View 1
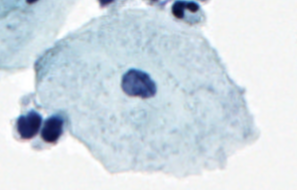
Papanicolaou-stained cervical cytology.
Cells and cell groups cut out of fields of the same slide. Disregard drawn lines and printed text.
Read as intermediate squamous cell(s).
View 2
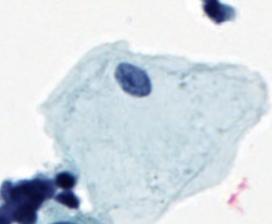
Intermediate squamous cell(s). Category: normal cellular component.
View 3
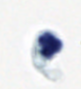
The finding here is polymorphonuclear neutrophil(s).
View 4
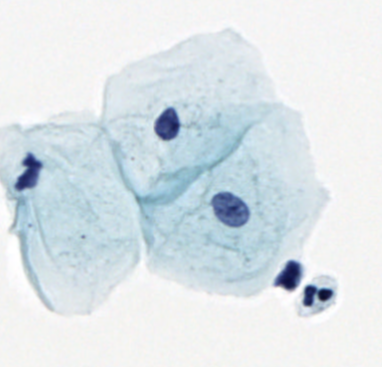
This shows intermediate squamous cell(s).
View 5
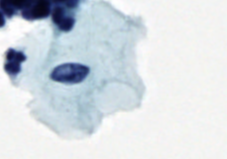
The finding here is intermediate squamous cell(s).
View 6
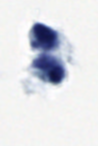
The finding here is polymorphonuclear neutrophil(s).
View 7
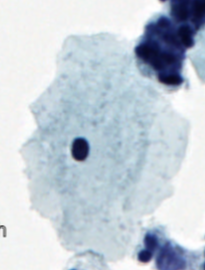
This shows superficial squamous cell(s).
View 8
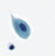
This shows squamous metaplasia.